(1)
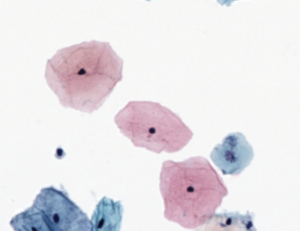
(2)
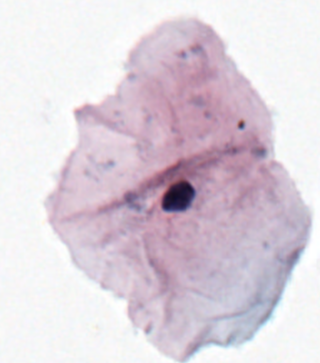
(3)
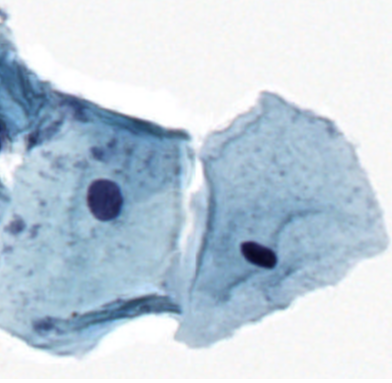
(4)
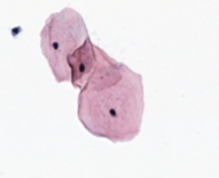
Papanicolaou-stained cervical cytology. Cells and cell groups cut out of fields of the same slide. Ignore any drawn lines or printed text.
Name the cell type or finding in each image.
Image 1: superficial squamous cell(s)
Image 2: superficial squamous cell(s)
Image 3: intermediate squamous cell(s)
Image 4: superficial squamous cell(s)